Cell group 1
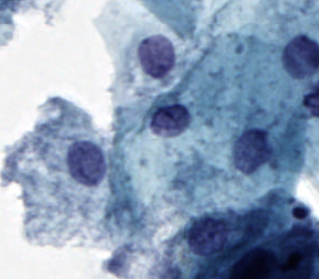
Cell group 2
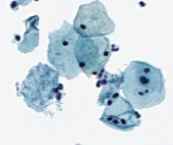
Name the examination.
Cervical cytology, Papanicolaou stain.
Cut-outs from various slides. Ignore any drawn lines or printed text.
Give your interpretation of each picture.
Cell group 1: intermediate squamous cell(s)
Cell group 2: intermediate squamous cell(s)